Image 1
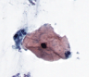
Pap test, light microscopy.
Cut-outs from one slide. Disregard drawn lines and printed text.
Interpretation: superficial squamous cell(s).
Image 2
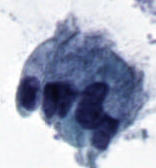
Endocervical glandular cell(s). Category: normal cellular component.
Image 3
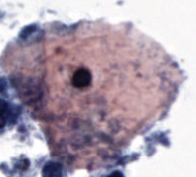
Read as superficial squamous cell(s).